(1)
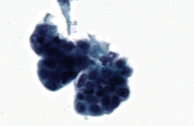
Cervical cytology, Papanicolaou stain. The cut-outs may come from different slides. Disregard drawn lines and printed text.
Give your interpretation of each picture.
Atypical glandular cells, favor neoplastic (AGC-FN).
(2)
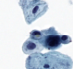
Interpretation: ASC-H.
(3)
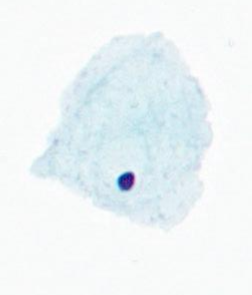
Seen here: superficial squamous cell(s) (category: normal cellular component).
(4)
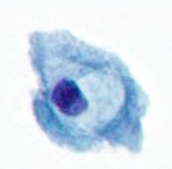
Seen here: low-grade squamous intraepithelial lesion (LSIL) (category: epithelial cell abnormality, squamous).
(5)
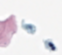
Interpretation: Trichomonas vaginalis.